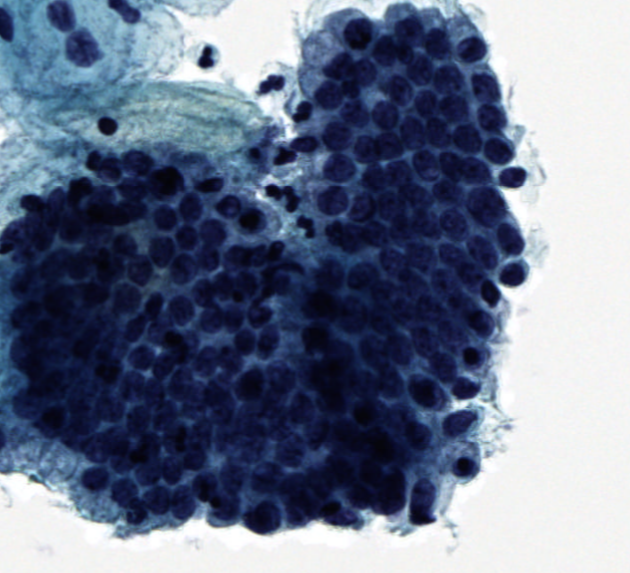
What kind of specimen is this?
Papanicolaou-stained cervical cytology.
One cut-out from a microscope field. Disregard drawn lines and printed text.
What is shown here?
Read as endocervical glandular cell(s).